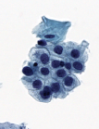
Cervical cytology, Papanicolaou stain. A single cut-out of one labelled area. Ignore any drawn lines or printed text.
LSIL.